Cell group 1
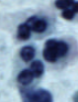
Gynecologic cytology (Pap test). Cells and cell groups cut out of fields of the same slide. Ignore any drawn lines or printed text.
Interpretation: neutrophil(s).
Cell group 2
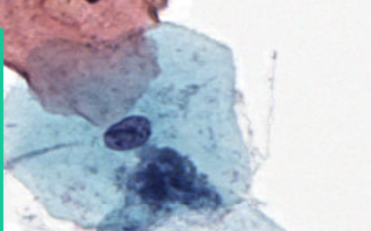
Interpretation: intermediate squamous cell(s).
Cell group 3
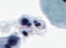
Interpretation: neutrophil(s).
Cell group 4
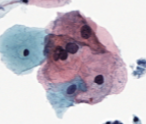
Atypical squamous cells of undetermined significance (ASC-US). Category: epithelial cell abnormality, squamous.
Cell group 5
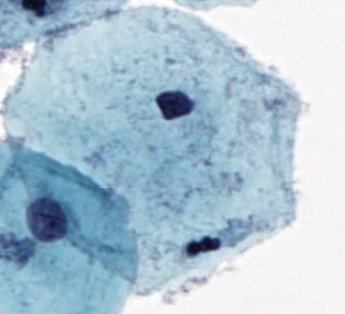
Superficial squamous cell(s). Category: normal cellular component.